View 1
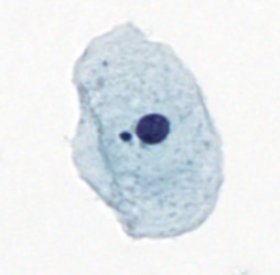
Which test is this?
Papanicolaou-stained cervical cytology.
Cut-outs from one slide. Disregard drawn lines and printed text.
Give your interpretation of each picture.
Read as intermediate squamous cell(s).
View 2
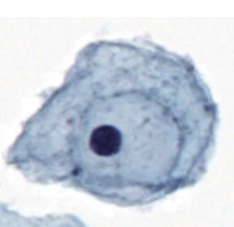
This shows intermediate squamous cell(s).
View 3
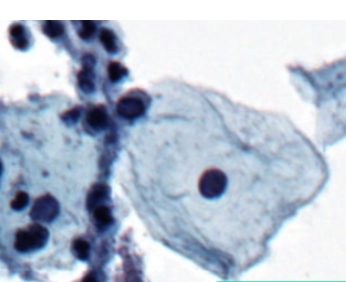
The finding here is superficial squamous cell(s).
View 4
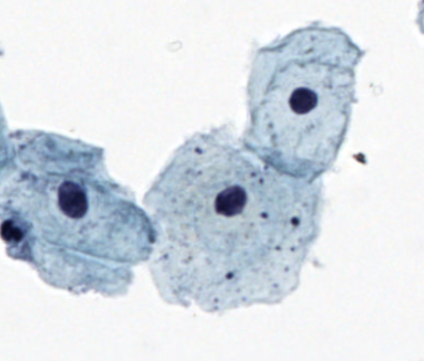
This shows intermediate squamous cell(s).